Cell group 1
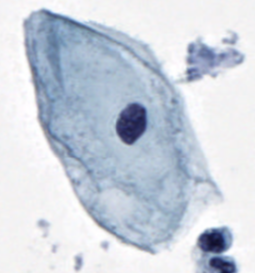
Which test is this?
Cervical cytology, Papanicolaou stain.
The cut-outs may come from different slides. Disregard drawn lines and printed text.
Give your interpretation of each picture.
Intermediate squamous cell(s).
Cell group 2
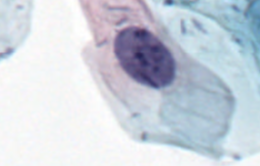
LSIL. Category: epithelial cell abnormality, squamous.
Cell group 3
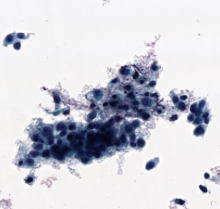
Read as squamous cell carcinoma (SCC).
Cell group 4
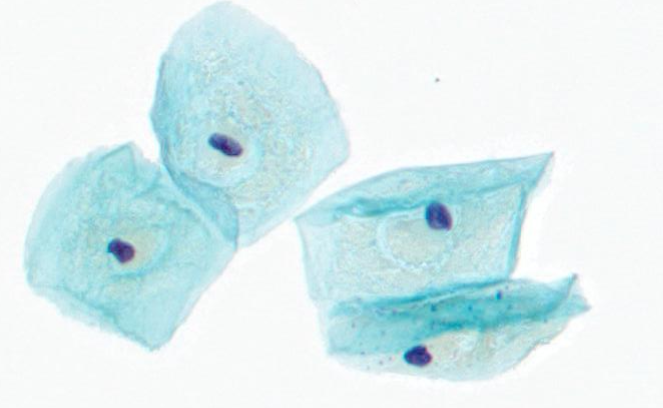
Intermediate squamous cell(s).
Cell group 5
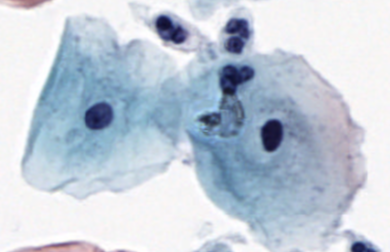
Read as superficial squamous cell(s).